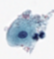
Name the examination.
Pap test, light microscopy.
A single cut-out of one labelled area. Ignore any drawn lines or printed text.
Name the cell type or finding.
Parabasal cell(s).